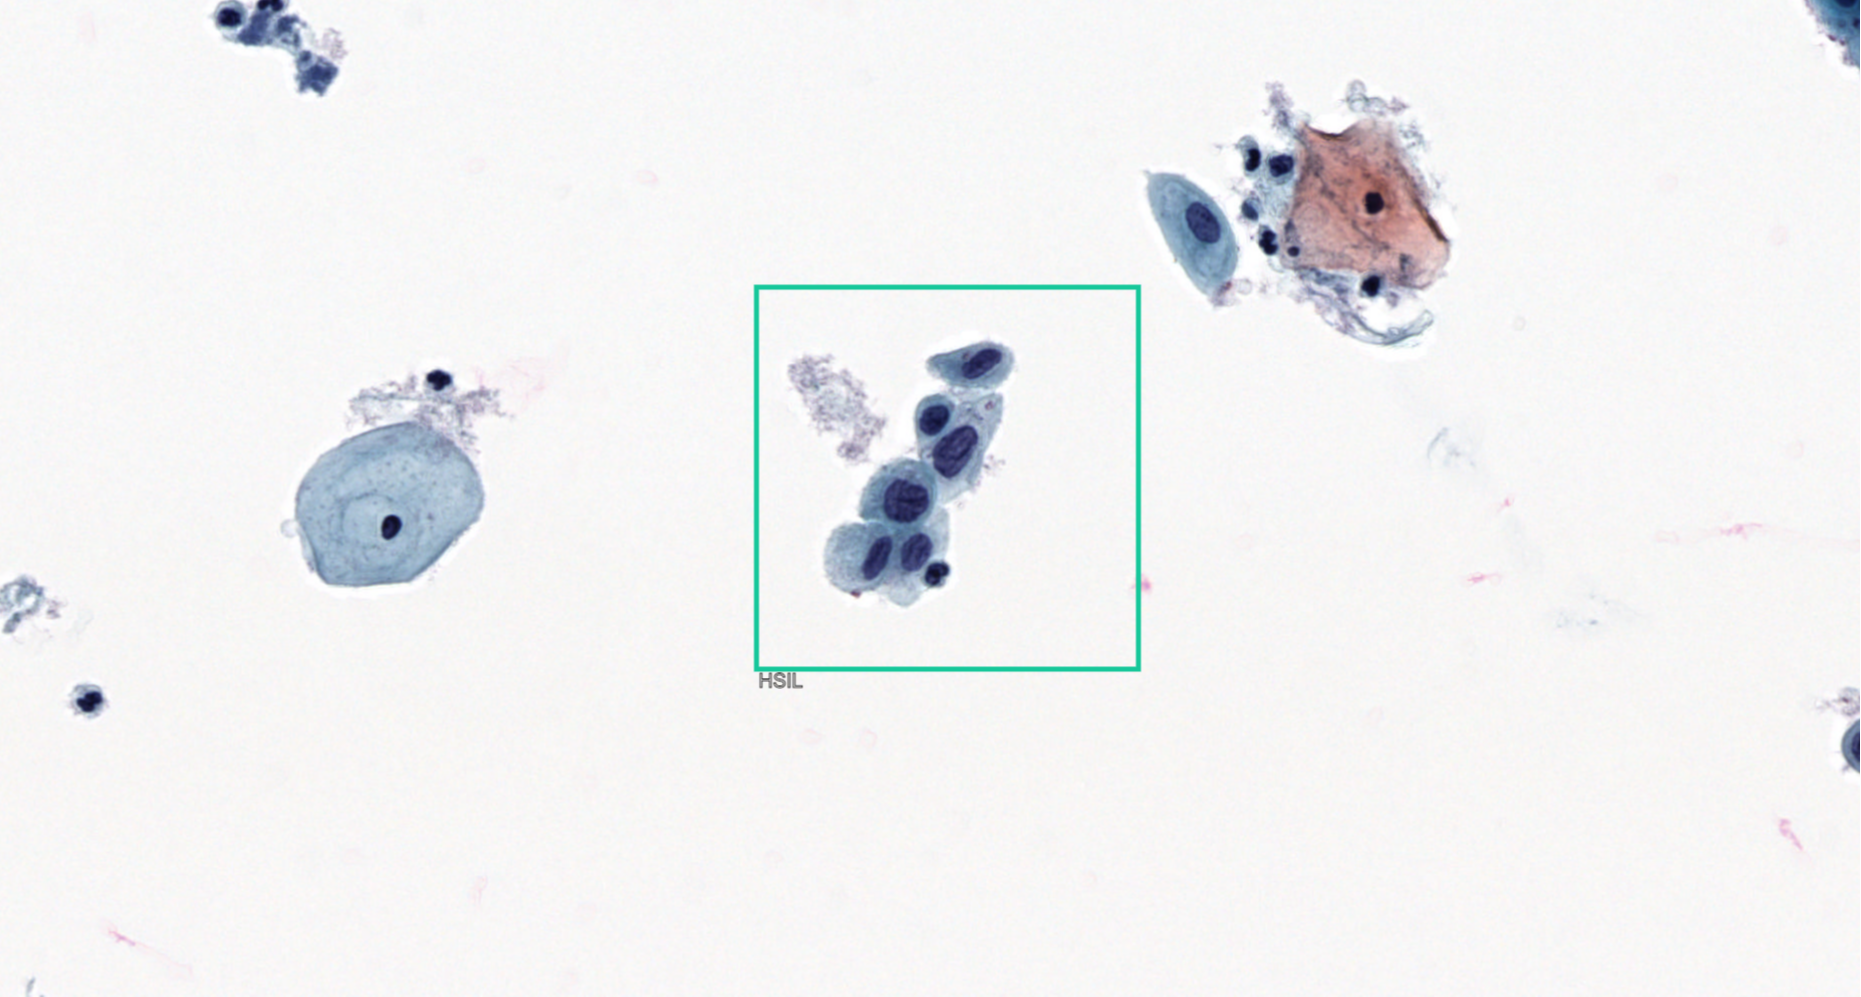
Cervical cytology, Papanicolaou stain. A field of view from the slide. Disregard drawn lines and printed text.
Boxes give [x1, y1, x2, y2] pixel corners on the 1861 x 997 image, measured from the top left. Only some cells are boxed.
Intermediate squamous cell(s) at [233, 347, 647, 656]
High-grade squamous intraepithelial lesion (HSIL) at [757, 288, 1139, 670]